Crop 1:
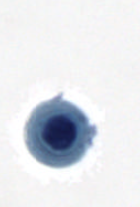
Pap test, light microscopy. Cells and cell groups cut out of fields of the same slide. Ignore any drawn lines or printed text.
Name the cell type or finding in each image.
Interpretation: basal cell(s).
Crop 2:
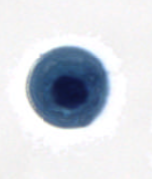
Parabasal cell(s).
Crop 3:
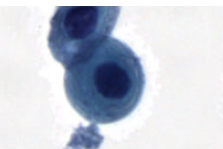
Parabasal cell(s). Category: normal cellular component.
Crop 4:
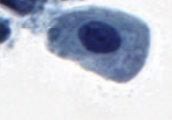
Seen here: parabasal cell(s) (category: normal cellular component).
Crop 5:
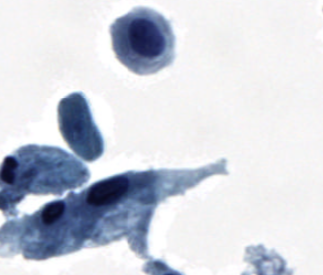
Seen here: parabasal cell(s) (category: normal cellular component).